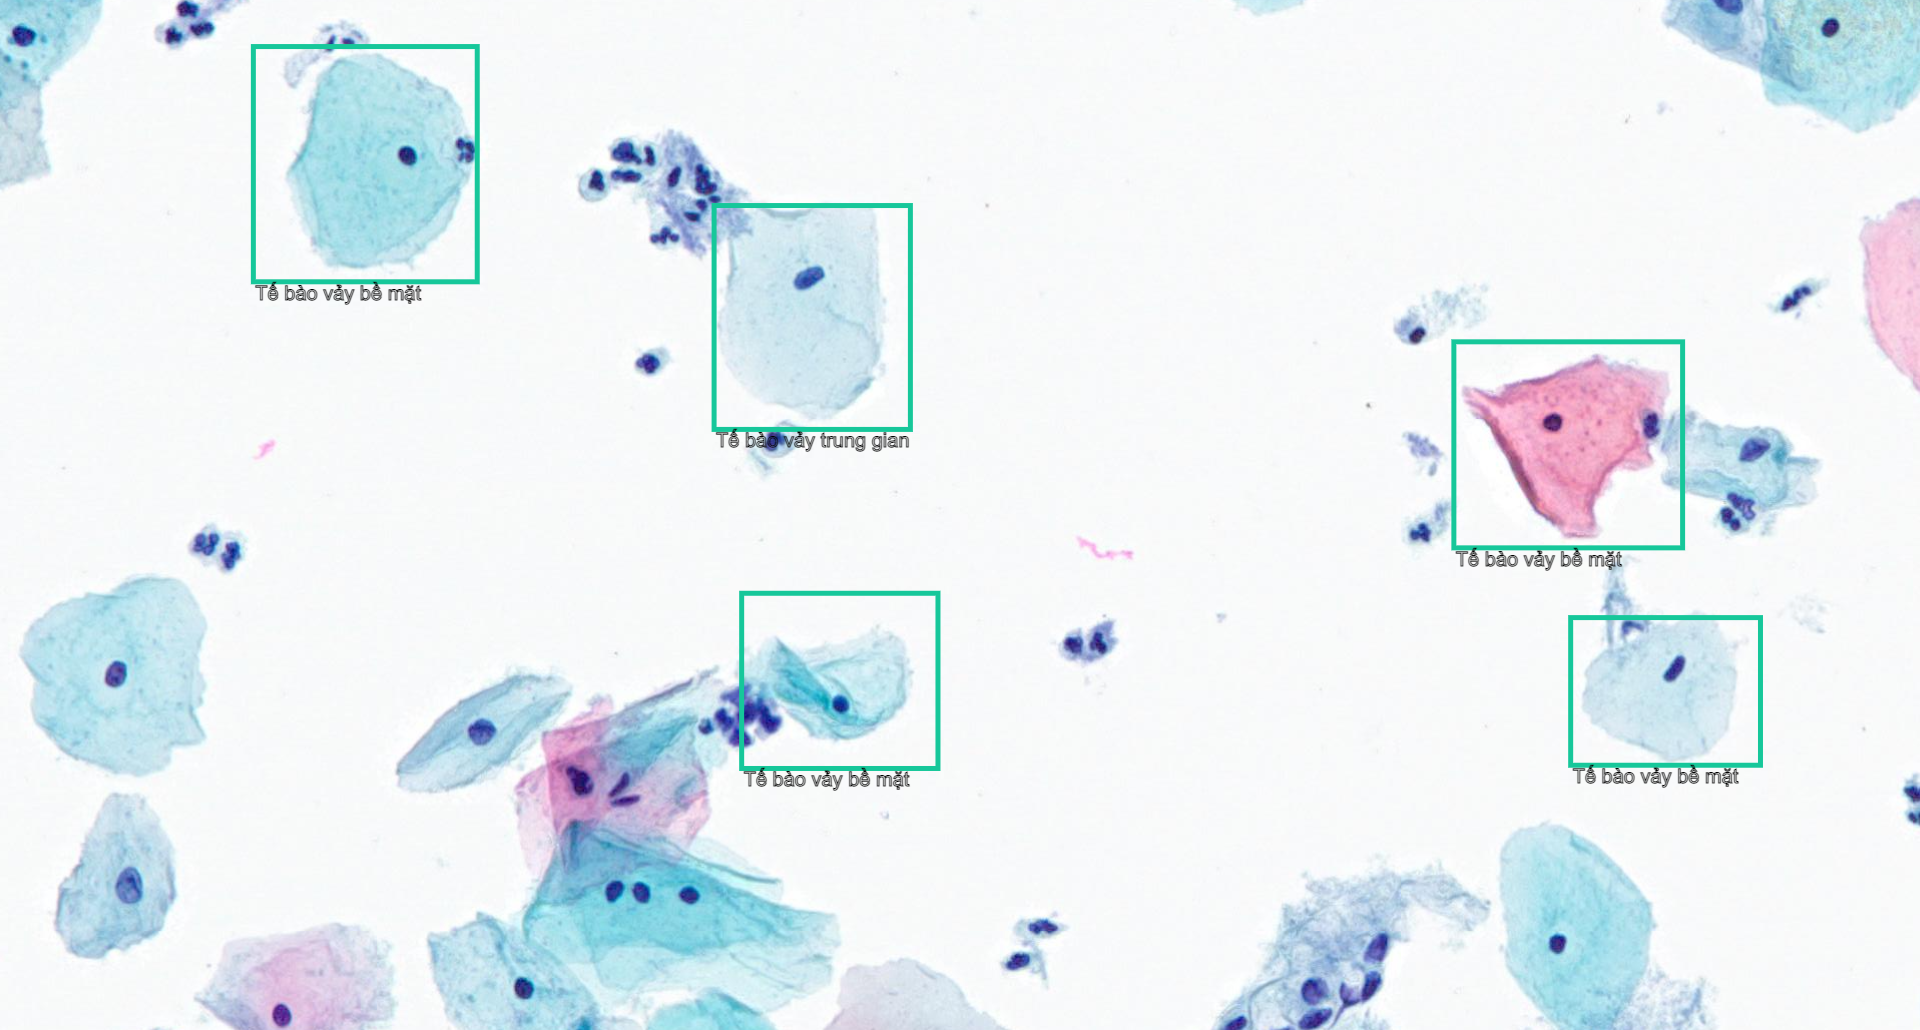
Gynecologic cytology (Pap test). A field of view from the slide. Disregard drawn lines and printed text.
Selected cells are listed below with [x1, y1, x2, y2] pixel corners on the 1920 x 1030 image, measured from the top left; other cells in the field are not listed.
Superficial squamous cell(s) at [253, 47, 477, 282]
Superficial squamous cell(s) at [714, 206, 910, 429]
Superficial squamous cell(s) at [742, 593, 938, 768]
Superficial squamous cell(s) at [1454, 342, 1683, 548]
Superficial squamous cell(s) at [1571, 618, 1760, 765]